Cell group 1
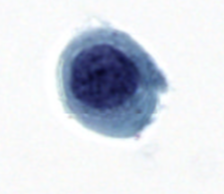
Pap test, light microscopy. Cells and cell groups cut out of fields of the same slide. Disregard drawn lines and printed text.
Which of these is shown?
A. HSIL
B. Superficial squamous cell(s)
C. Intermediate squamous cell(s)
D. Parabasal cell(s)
A. HSIL
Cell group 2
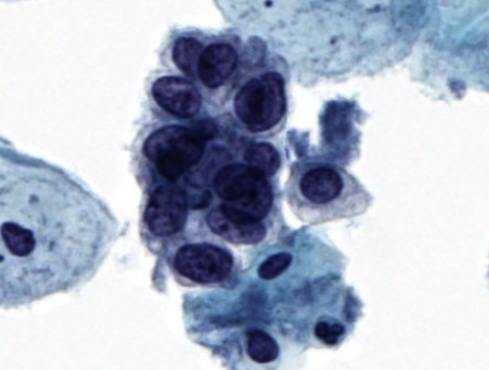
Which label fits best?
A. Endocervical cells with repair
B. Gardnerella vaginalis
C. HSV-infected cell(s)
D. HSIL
D. HSIL